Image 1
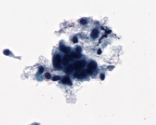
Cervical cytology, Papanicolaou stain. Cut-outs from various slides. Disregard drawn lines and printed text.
The finding here is atypical squamous cells, cannot exclude HSIL (ASC-H).
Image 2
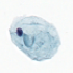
Interpretation: intermediate squamous cell(s).
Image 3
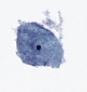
The finding here is Gardnerella vaginalis (shift in flora suggestive of bacterial vaginosis).
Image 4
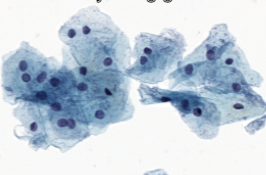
Read as intermediate squamous cell(s).